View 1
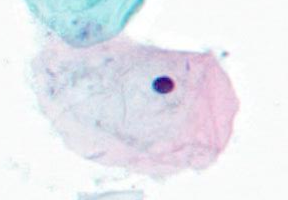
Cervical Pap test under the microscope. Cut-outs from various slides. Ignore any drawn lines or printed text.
Finding: superficial squamous cell(s)
Category: normal cellular component
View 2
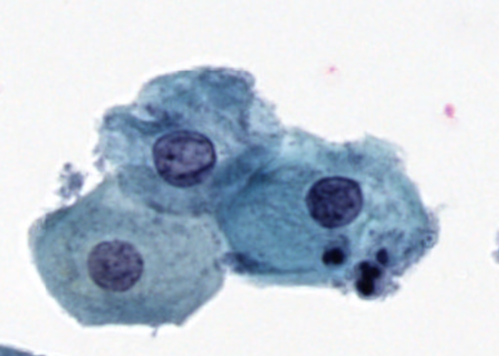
Finding: squamous metaplasia
Category: non-neoplastic finding
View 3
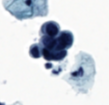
Finding: high-grade squamous intraepithelial lesion (HSIL)
Category: epithelial cell abnormality, squamous
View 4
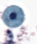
Finding: squamous metaplasia
Category: non-neoplastic finding
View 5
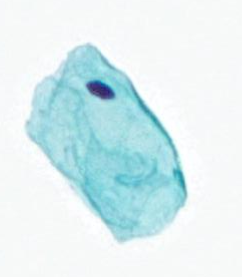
Finding: superficial squamous cell(s)
Category: normal cellular component